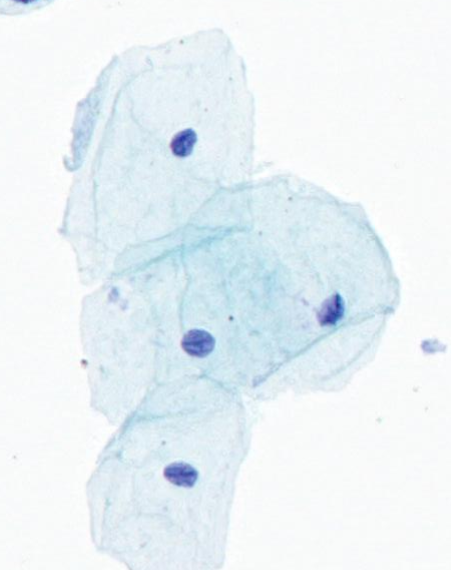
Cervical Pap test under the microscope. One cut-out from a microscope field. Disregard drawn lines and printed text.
Intermediate squamous cell(s).